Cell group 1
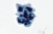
Papanicolaou-stained cervical cytology.
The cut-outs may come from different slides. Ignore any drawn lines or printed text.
Read as neutrophil(s).
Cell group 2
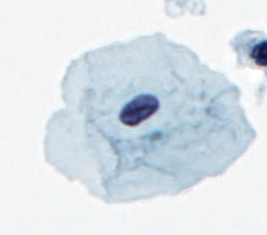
This shows intermediate squamous cell(s).
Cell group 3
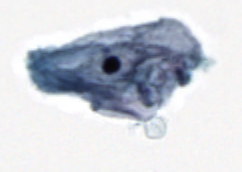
Seen here: intermediate squamous cell(s) (category: normal cellular component).
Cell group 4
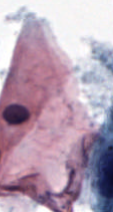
Interpretation: superficial squamous cell(s).
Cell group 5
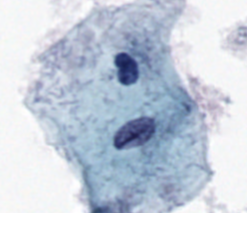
Read as intermediate squamous cell(s).
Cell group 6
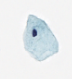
Interpretation: intermediate squamous cell(s).